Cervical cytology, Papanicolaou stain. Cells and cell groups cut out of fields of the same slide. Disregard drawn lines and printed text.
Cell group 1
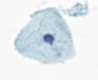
Finding: intermediate squamous cell(s)
Category: normal cellular component
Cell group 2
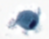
Finding: endocervical glandular cell(s)
Category: normal cellular component
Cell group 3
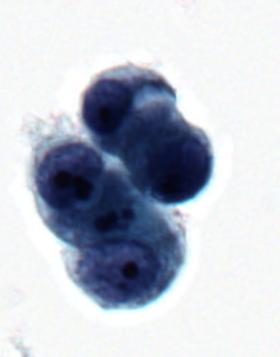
Finding: atypical endocervical cells, NOS
Category: epithelial cell abnormality, glandular
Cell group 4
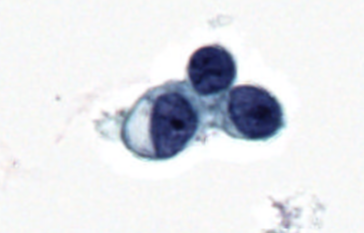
Finding: endocervical glandular cell(s)
Category: normal cellular component
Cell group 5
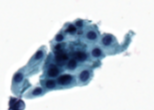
Finding: squamous metaplasia
Category: non-neoplastic finding
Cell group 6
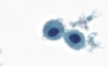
Finding: parabasal cell(s)
Category: normal cellular component
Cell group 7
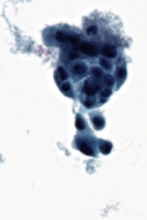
Finding: endocervical glandular cell(s)
Category: normal cellular component
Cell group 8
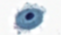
Finding: intermediate squamous cell(s)
Category: normal cellular component